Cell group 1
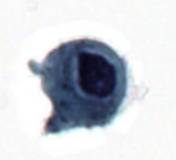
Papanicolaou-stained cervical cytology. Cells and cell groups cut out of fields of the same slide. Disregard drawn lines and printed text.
Atypical squamous cells, cannot exclude HSIL (ASC-H). Category: epithelial cell abnormality, squamous.
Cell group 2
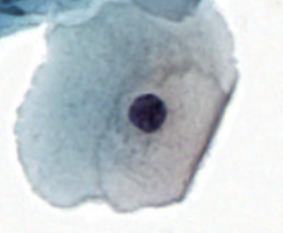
Superficial squamous cell(s). Category: normal cellular component.
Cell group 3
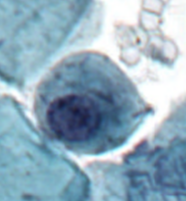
Parabasal cell(s). Category: normal cellular component.
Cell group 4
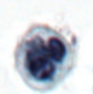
Interpretation: polymorphonuclear neutrophil(s).
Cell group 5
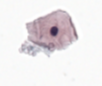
Seen here: superficial squamous cell(s) (category: normal cellular component).
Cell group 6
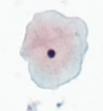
Superficial squamous cell(s). Category: normal cellular component.